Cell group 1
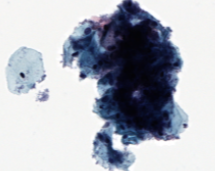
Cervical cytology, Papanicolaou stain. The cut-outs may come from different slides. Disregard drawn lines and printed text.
Interpretation: Gardnerella vaginalis.
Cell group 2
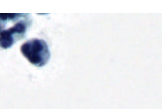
Neutrophil(s).
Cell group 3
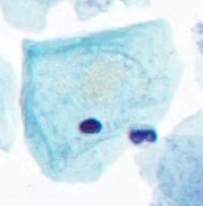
The finding here is intermediate squamous cell(s).
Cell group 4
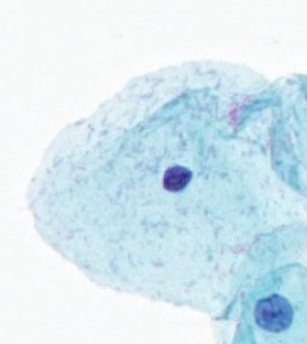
This shows superficial squamous cell(s).